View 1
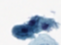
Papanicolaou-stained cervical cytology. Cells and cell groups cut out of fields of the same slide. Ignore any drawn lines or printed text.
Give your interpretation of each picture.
Squamous metaplasia.
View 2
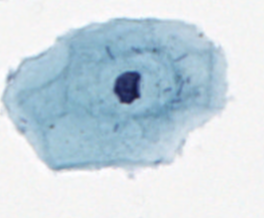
Interpretation: intermediate squamous cell(s).
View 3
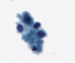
This shows squamous metaplasia.
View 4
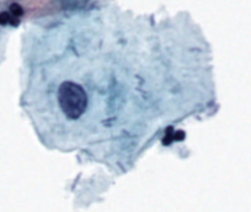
Interpretation: intermediate squamous cell(s).
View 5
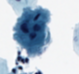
The finding here is squamous metaplasia.